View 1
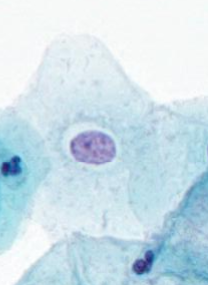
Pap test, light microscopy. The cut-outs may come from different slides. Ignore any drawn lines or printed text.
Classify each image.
Interpretation: squamous cell(s) with a perinuclear halo.
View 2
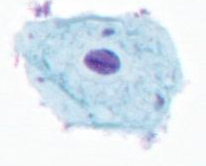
Read as intermediate squamous cell(s).
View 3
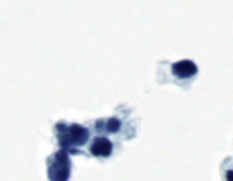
The finding here is polymorphonuclear neutrophil(s).
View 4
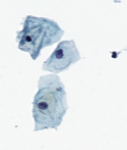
Seen here: intermediate squamous cell(s) (category: normal cellular component).
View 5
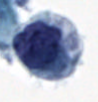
High-grade squamous intraepithelial lesion (HSIL). Category: epithelial cell abnormality, squamous.
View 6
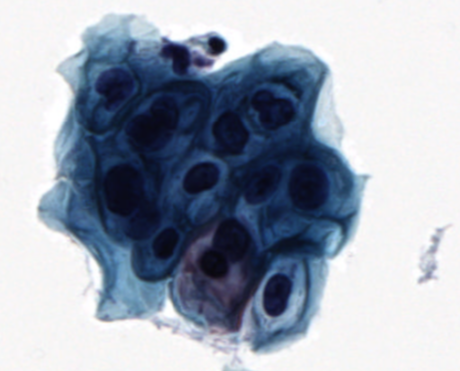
LSIL. Category: epithelial cell abnormality, squamous.
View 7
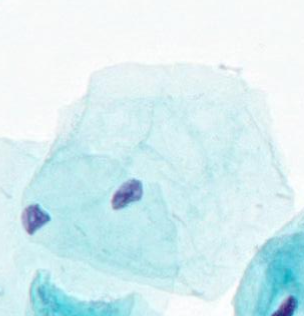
Interpretation: intermediate squamous cell(s).
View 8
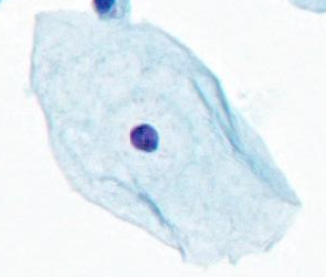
Superficial squamous cell(s). Category: normal cellular component.